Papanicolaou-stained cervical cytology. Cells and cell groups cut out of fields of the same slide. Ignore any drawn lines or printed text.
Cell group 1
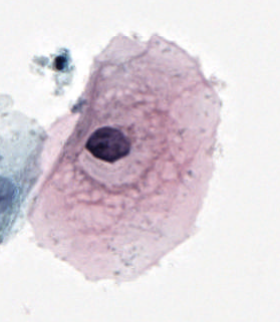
Read as intermediate squamous cell(s).
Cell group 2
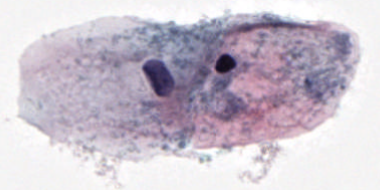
This shows superficial squamous cell(s).
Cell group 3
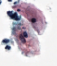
Superficial squamous cell(s).
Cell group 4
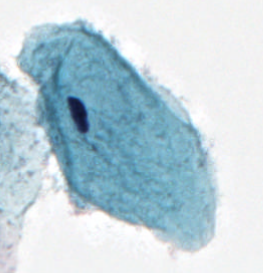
This shows superficial squamous cell(s).
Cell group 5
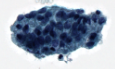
Endocervical glandular cell(s). Category: normal cellular component.